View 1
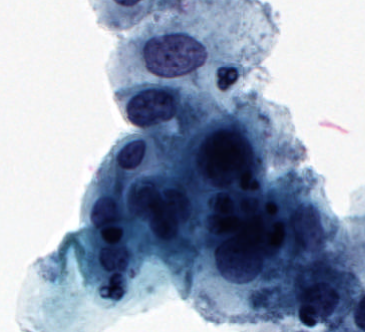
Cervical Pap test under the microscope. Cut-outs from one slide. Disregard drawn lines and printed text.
Seen here: atypical squamous cells, cannot exclude HSIL (ASC-H) (category: epithelial cell abnormality, squamous).
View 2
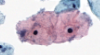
Superficial squamous cell(s). Category: normal cellular component.
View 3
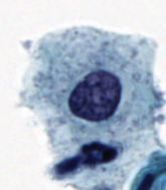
Read as LSIL.
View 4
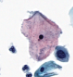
Interpretation: superficial squamous cell(s).
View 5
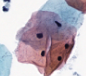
Read as superficial squamous cell(s).